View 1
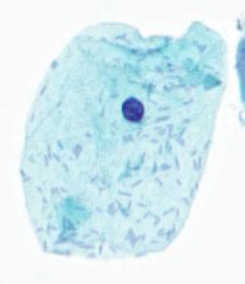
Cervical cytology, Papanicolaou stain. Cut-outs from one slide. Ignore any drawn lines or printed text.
Finding: superficial squamous cell(s)
Category: normal cellular component
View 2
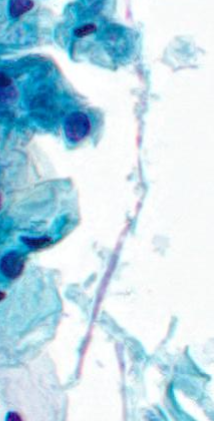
Finding: fungal organisms morphologically consistent with Candida spp.
Category: organism
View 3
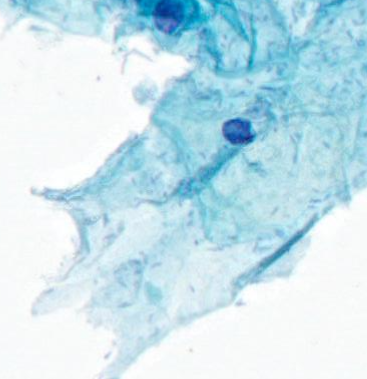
Finding: superficial squamous cell(s)
Category: normal cellular component
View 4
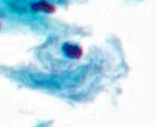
Finding: superficial squamous cell(s)
Category: normal cellular component
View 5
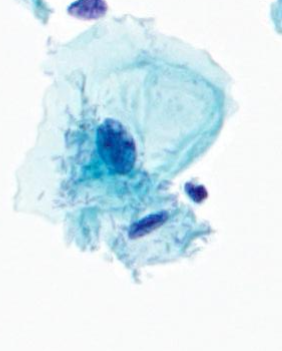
Finding: intermediate squamous cell(s)
Category: normal cellular component